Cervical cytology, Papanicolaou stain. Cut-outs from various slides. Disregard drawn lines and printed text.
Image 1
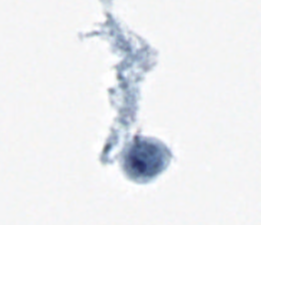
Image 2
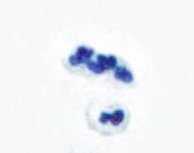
Image 1: Trichomonas vaginalis
Image 2: neutrophil(s)